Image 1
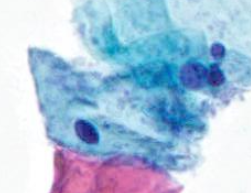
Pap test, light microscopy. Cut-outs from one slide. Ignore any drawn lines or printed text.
Seen here: shift in flora suggestive of bacterial vaginosis (category: organism).
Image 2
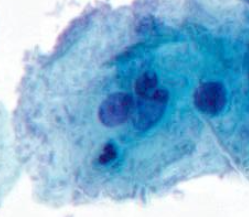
Seen here: shift in flora suggestive of bacterial vaginosis (category: organism).
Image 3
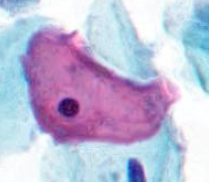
Read as superficial squamous cell(s).